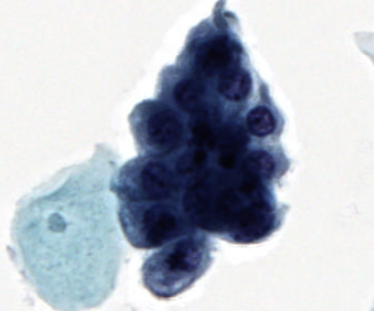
Cervical Pap test under the microscope.
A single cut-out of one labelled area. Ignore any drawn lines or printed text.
Interpretation: endocervical glandular cell(s).